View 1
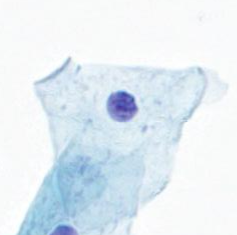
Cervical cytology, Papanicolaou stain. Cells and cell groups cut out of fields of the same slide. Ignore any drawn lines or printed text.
{"finding": "LSIL", "category": "epithelial cell abnormality, squamous"}
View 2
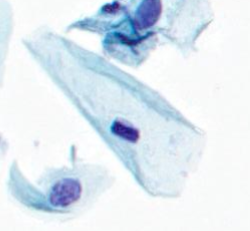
{"finding": "ASC-US", "category": "epithelial cell abnormality, squamous"}
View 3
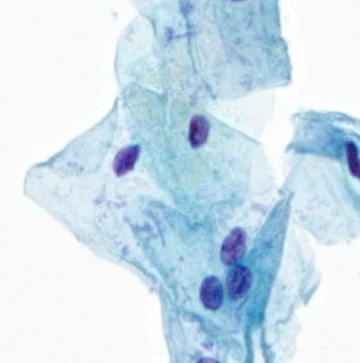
{"finding": "ASC-US", "category": "epithelial cell abnormality, squamous"}
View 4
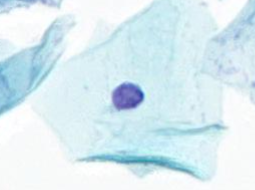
{"finding": "ASC-US", "category": "epithelial cell abnormality, squamous"}